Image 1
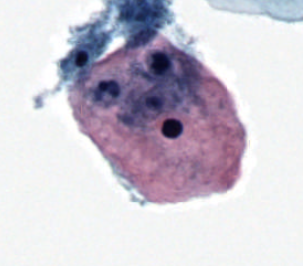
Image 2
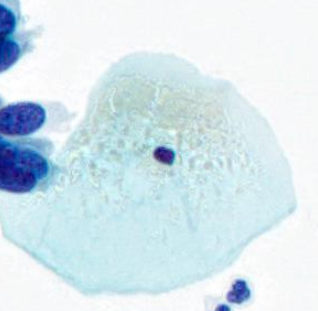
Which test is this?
Pap test, light microscopy.
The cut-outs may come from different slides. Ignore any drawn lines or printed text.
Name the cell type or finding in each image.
Image 1: superficial squamous cell(s)
Image 2: superficial squamous cell(s)